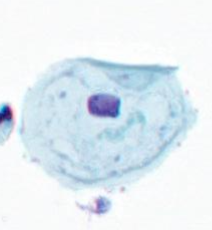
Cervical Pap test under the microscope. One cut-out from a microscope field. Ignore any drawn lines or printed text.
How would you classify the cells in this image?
The finding here is intermediate squamous cell(s).